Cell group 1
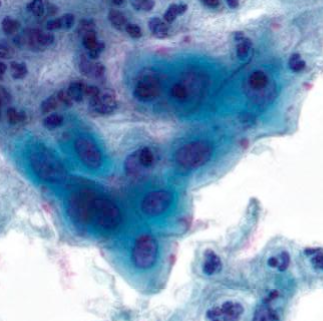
Pap test, light microscopy.
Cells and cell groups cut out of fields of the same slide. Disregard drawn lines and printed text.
Finding: squamous metaplasia
Category: non-neoplastic finding
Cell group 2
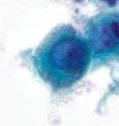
Finding: high-grade squamous intraepithelial lesion (HSIL)
Category: epithelial cell abnormality, squamous
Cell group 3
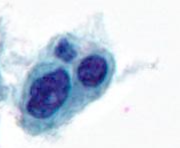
Finding: high-grade squamous intraepithelial lesion (HSIL)
Category: epithelial cell abnormality, squamous
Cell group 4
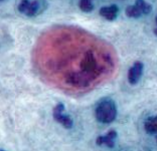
Finding: squamous cell carcinoma
Category: epithelial cell abnormality, squamous
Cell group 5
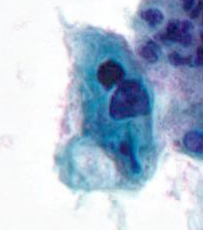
Finding: squamous cell carcinoma
Category: epithelial cell abnormality, squamous